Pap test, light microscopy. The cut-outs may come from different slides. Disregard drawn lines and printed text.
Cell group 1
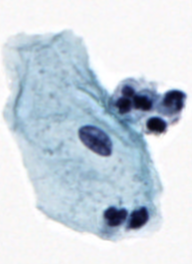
Intermediate squamous cell(s).
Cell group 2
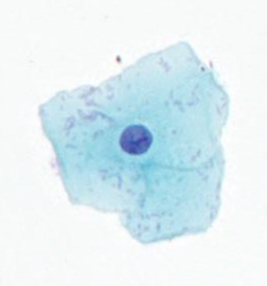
Read as intermediate squamous cell(s).
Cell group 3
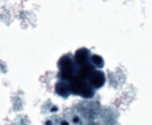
This shows endometrial cells.
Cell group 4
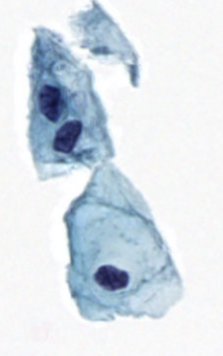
This shows intermediate squamous cell(s).